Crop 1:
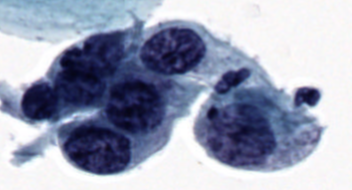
Cervical Pap test under the microscope.
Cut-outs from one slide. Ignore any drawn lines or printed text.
HSIL. Category: epithelial cell abnormality, squamous.
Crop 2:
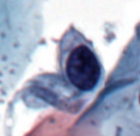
Seen here: HSIL (category: epithelial cell abnormality, squamous).
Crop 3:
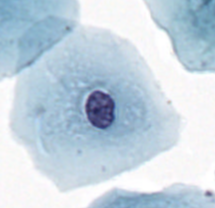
Seen here: intermediate squamous cell(s) (category: normal cellular component).
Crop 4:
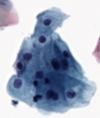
Read as intermediate squamous cell(s).
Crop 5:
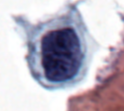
HSIL. Category: epithelial cell abnormality, squamous.